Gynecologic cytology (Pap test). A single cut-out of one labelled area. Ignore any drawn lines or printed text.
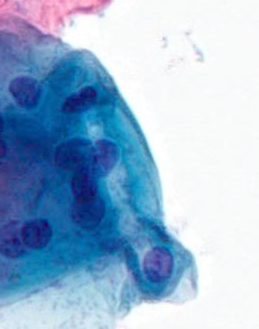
Atypical squamous cells of undetermined significance (ASC-US). Category: epithelial cell abnormality, squamous.